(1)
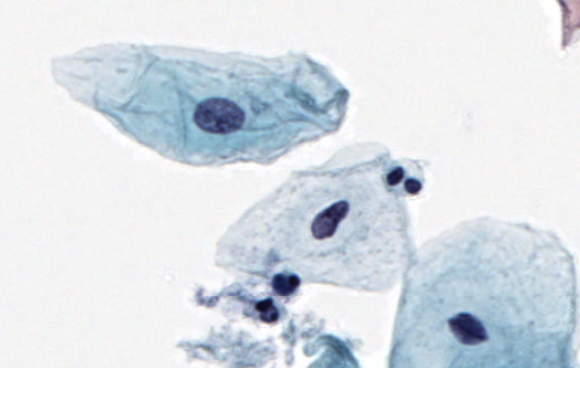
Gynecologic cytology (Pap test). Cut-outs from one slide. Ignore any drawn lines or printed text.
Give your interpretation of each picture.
Intermediate squamous cell(s).
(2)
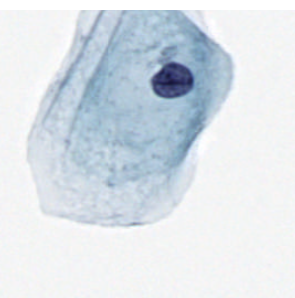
The finding here is intermediate squamous cell(s).
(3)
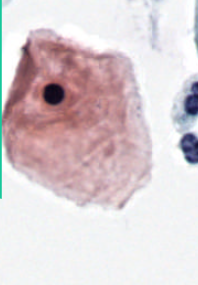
This shows superficial squamous cell(s).